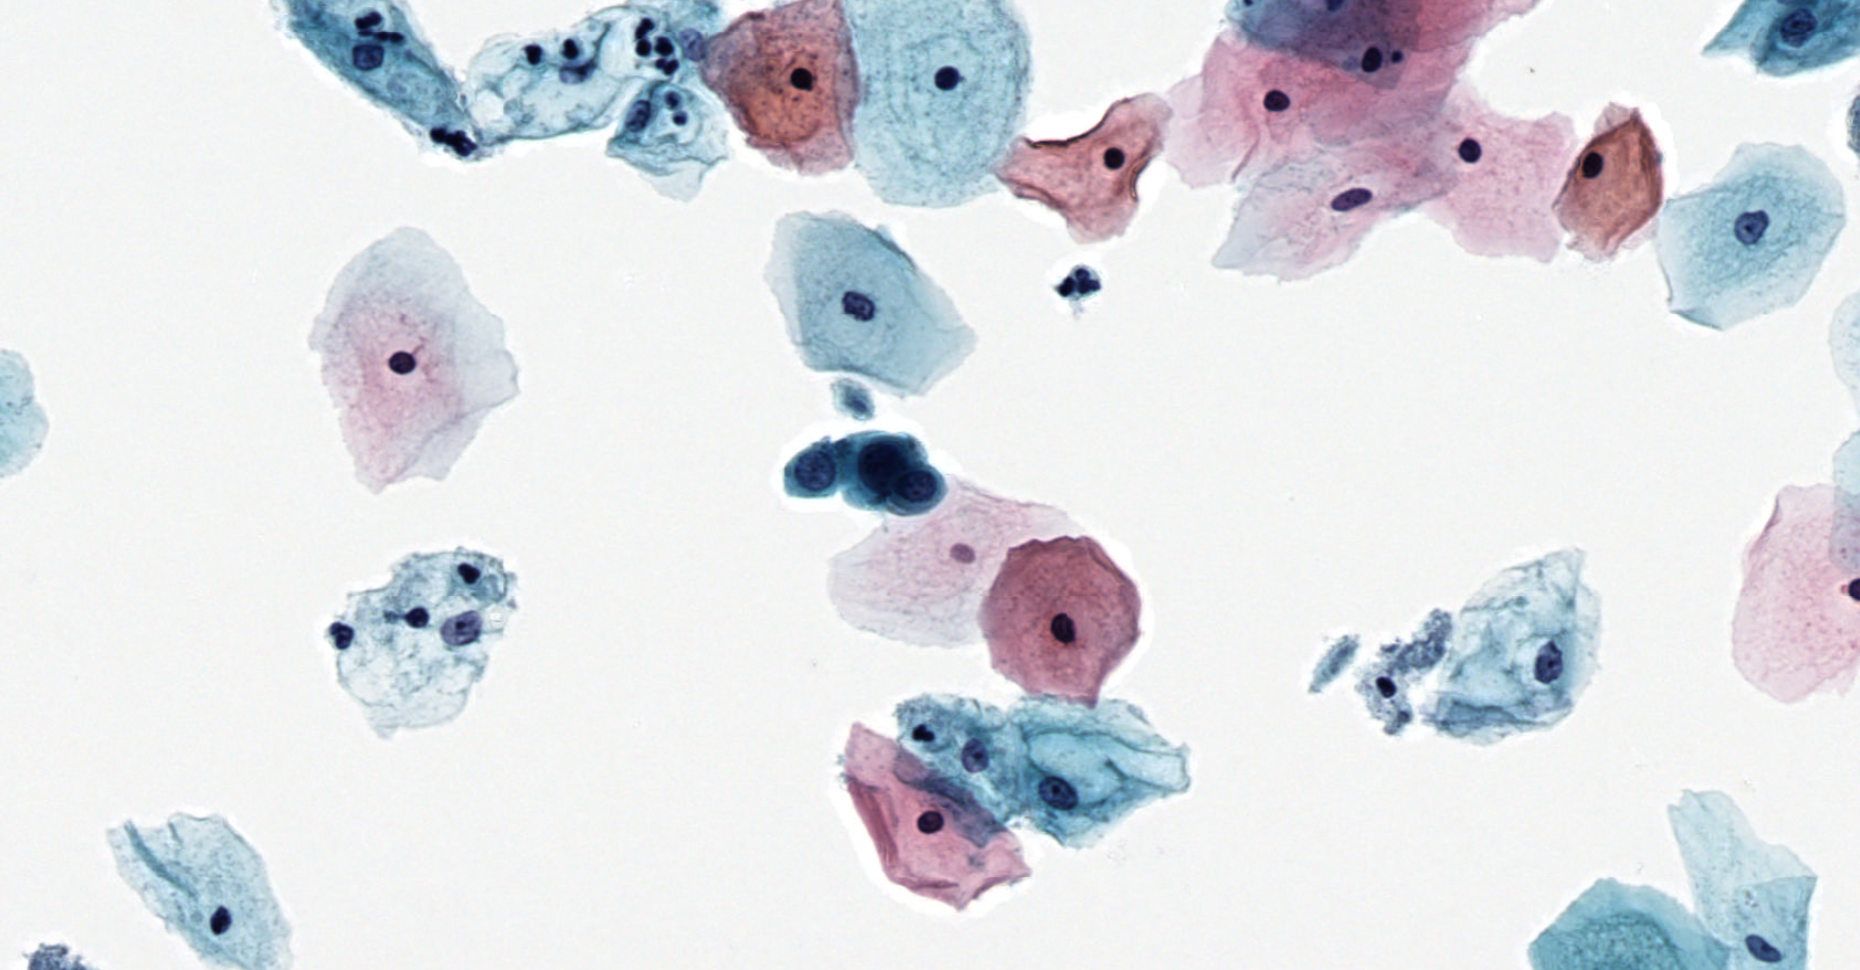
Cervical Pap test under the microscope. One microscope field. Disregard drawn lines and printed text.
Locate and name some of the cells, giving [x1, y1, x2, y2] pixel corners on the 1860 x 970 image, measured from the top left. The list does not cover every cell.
Squamous metaplasia at [685, 366, 1007, 624]